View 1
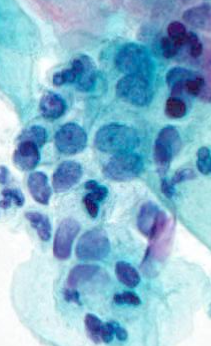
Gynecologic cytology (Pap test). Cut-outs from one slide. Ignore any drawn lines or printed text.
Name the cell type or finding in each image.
Interpretation: endocervical glandular cell(s).
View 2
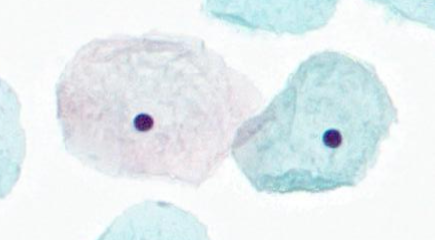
The finding here is superficial squamous cell(s).
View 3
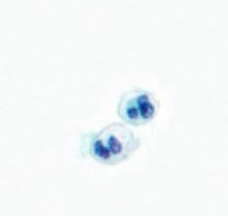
This shows neutrophil(s).
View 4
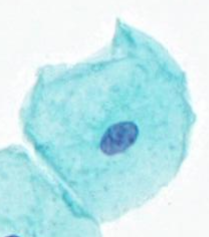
Interpretation: intermediate squamous cell(s).
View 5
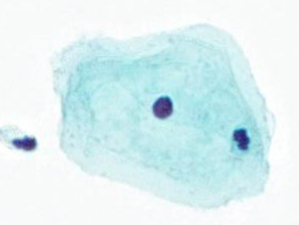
Read as superficial squamous cell(s).